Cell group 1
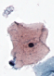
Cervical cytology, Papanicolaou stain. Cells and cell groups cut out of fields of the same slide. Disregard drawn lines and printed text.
This shows superficial squamous cell(s).
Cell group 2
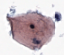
This shows superficial squamous cell(s).
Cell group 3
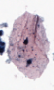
This shows superficial squamous cell(s).